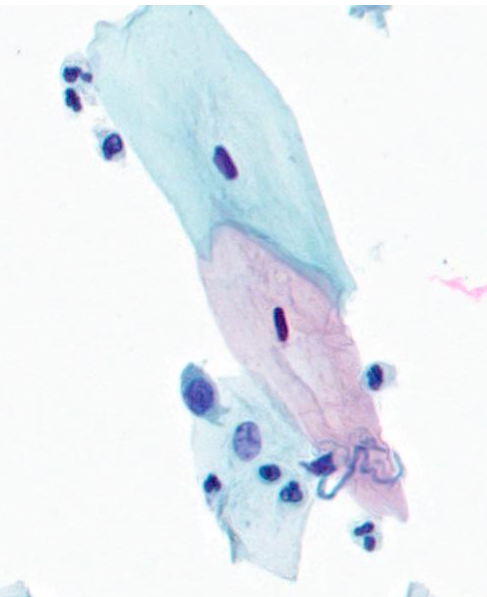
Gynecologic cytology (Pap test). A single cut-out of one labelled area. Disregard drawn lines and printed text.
This shows superficial squamous cell(s).